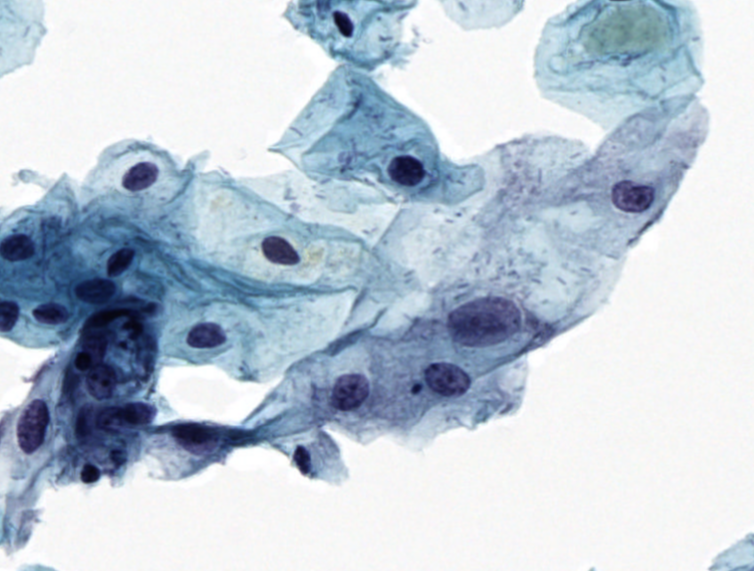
Cervical Pap test under the microscope.
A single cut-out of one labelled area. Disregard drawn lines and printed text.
Finding: atypical squamous cells of undetermined significance (ASC-US)
Category: epithelial cell abnormality, squamous